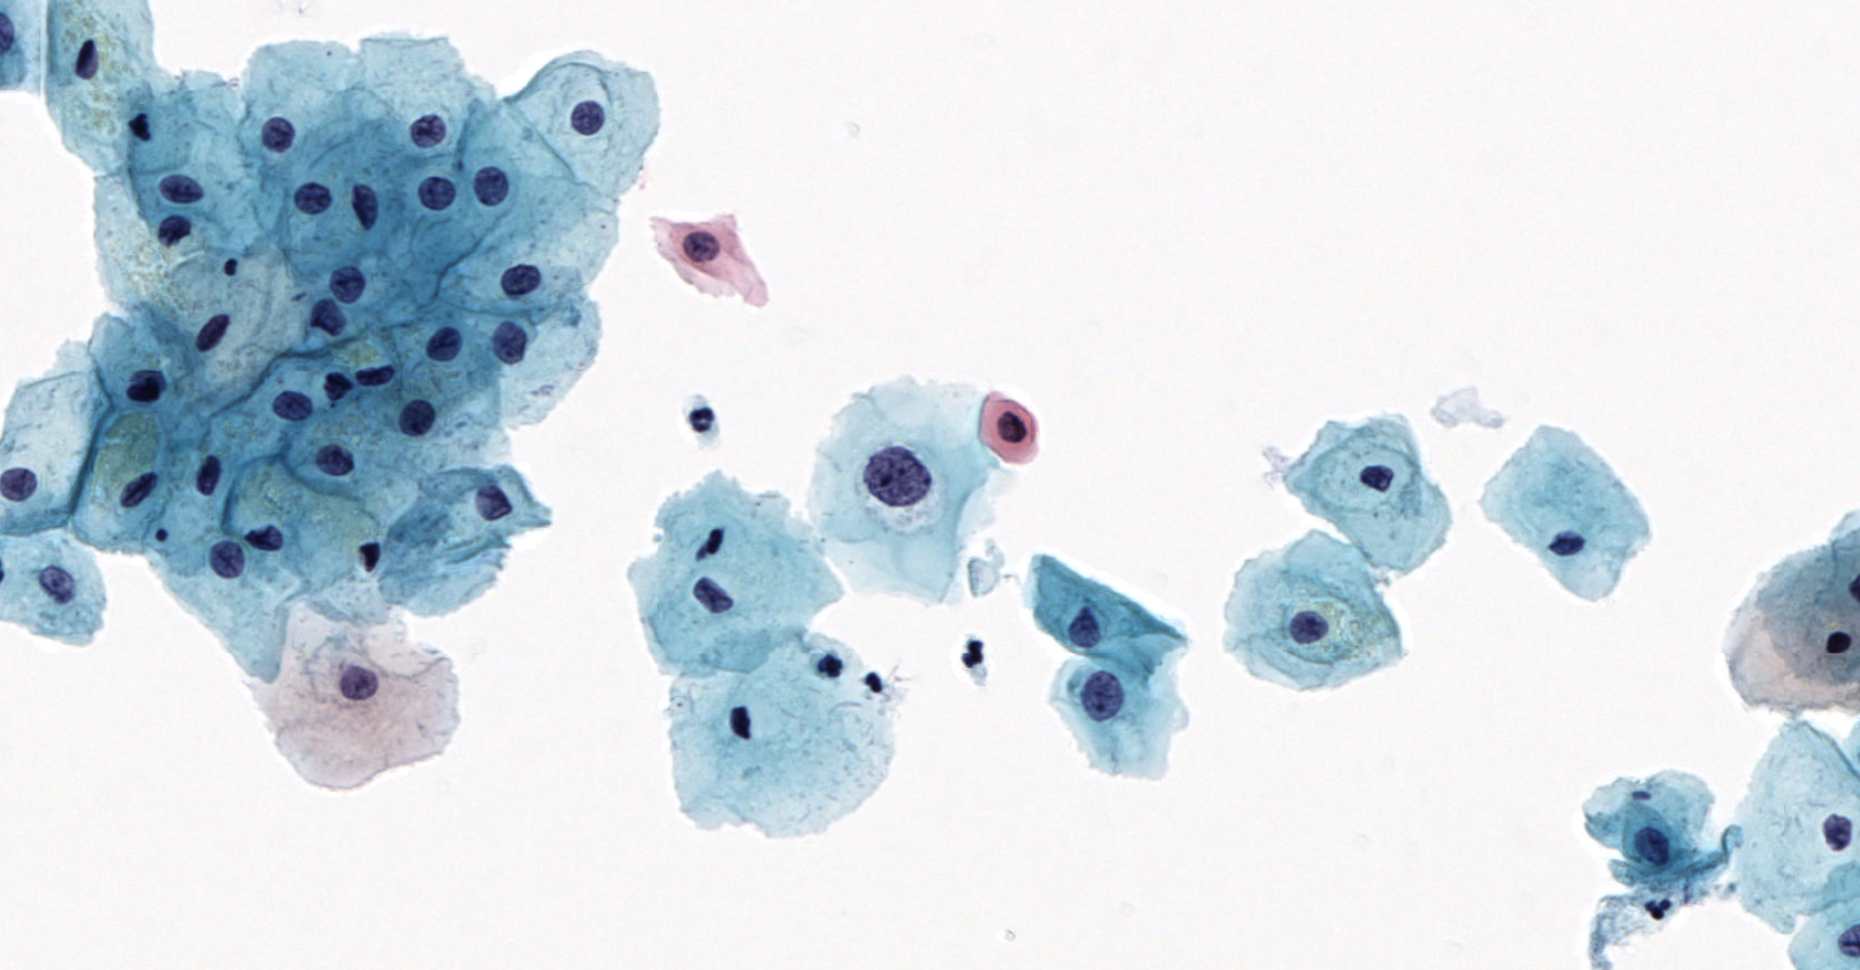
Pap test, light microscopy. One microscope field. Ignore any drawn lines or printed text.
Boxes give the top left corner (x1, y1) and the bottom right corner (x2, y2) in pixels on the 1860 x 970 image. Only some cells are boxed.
- x1=0, y1=480, x2=138, y2=665: intermediate squamous cell(s)
- x1=216, y1=44, x2=461, y2=262: intermediate squamous cell(s)
- x1=238, y1=576, x2=511, y2=792: intermediate squamous cell(s)
- x1=481, y1=18, x2=743, y2=230: intermediate squamous cell(s)
- x1=778, y1=355, x2=1056, y2=626: low-grade squamous intraepithelial lesion (LSIL)
- x1=1032, y1=639, x2=1214, y2=783: intermediate squamous cell(s)
- x1=1219, y1=539, x2=1418, y2=748: intermediate squamous cell(s)
- x1=1457, y1=409, x2=1677, y2=648: intermediate squamous cell(s)